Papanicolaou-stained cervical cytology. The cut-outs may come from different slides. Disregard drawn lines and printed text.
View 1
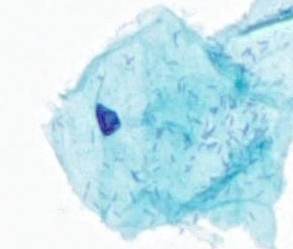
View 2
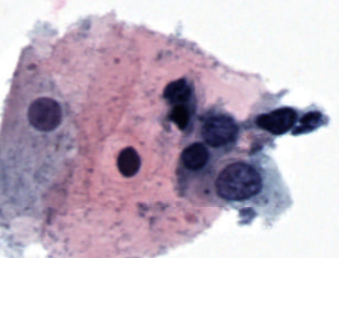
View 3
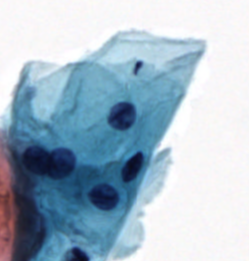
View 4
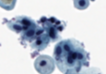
View 1: superficial squamous cell(s)
View 2: superficial squamous cell(s)
View 3: intermediate squamous cell(s)
View 4: ASC-H